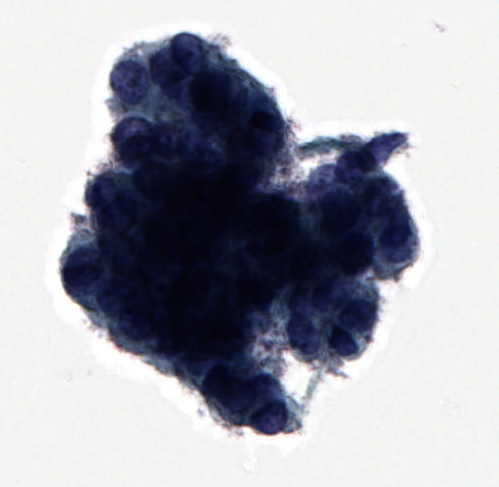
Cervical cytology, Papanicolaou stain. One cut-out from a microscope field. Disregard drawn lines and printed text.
Finding: HSIL
Category: epithelial cell abnormality, squamous